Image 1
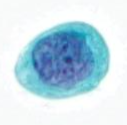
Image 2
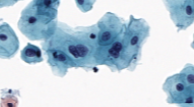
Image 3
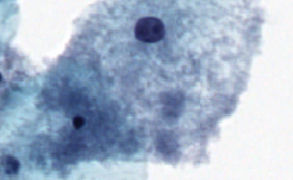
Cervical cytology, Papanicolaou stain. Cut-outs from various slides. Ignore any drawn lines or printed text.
Image 1: high-grade squamous intraepithelial lesion (HSIL)
Image 2: ASC-US
Image 3: Gardnerella vaginalis